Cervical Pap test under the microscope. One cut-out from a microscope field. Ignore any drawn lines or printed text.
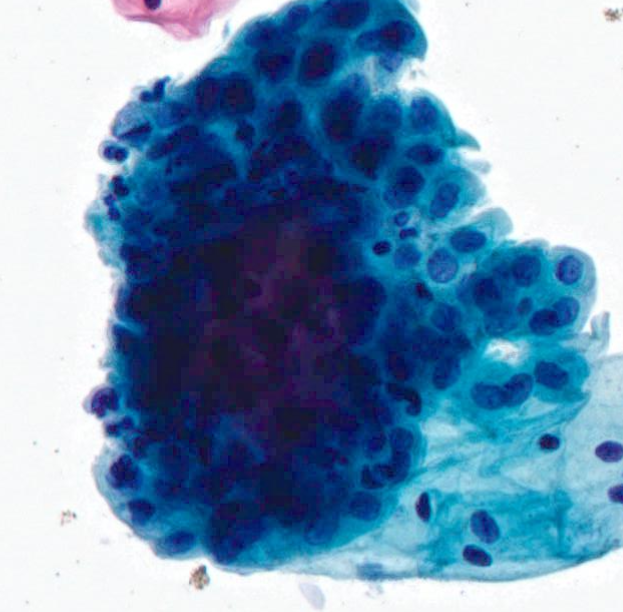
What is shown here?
Read as atypical squamous cells, cannot exclude HSIL (ASC-H).